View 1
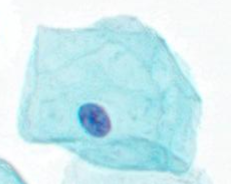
Gynecologic cytology (Pap test).
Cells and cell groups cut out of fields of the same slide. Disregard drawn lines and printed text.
Intermediate squamous cell(s). Category: normal cellular component.
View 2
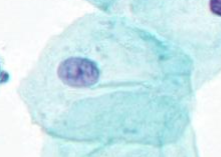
Interpretation: intermediate squamous cell(s).
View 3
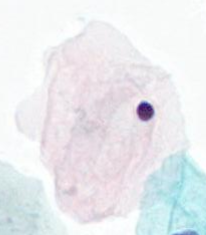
Interpretation: superficial squamous cell(s).
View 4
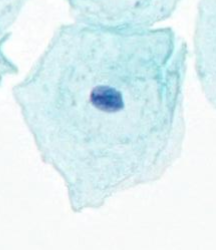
Interpretation: intermediate squamous cell(s).